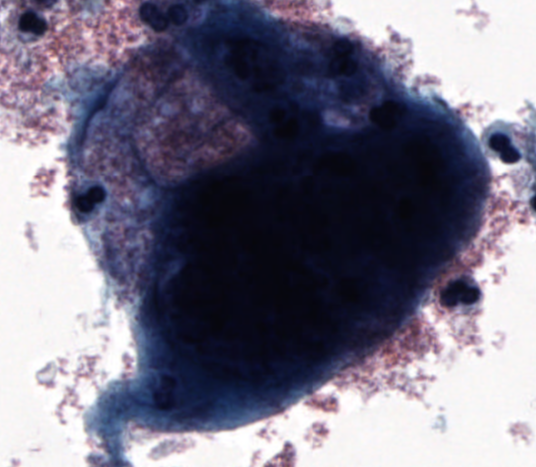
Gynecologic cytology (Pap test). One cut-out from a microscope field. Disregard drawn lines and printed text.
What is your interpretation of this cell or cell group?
The finding here is cell(s) infected with herpes simplex virus (HSV).